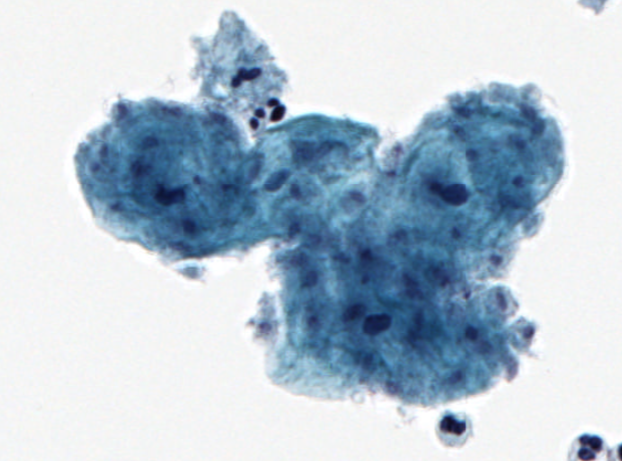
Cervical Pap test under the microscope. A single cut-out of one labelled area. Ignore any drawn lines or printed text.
Read as Trichomonas vaginalis.